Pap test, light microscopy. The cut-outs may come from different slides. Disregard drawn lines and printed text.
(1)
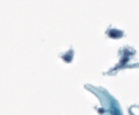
This shows Trichomonas vaginalis.
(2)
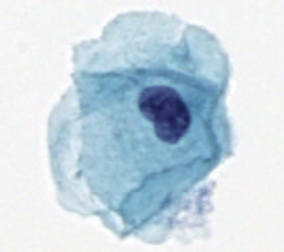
Interpretation: intermediate squamous cell(s).